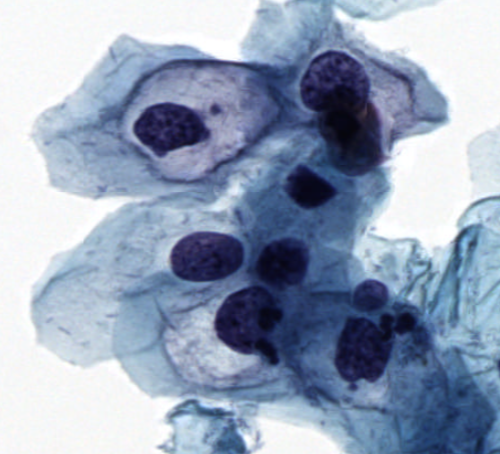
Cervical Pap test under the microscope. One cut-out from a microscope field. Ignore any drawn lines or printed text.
Finding: low-grade squamous intraepithelial lesion (LSIL)
Category: epithelial cell abnormality, squamous